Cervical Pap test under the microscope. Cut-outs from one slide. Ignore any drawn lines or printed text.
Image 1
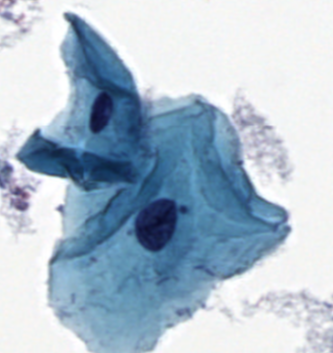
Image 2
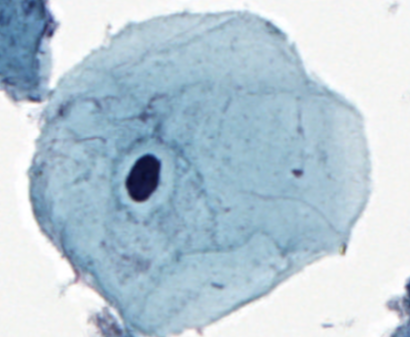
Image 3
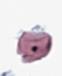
Image 1: intermediate squamous cell(s)
Image 2: superficial squamous cell(s)
Image 3: superficial squamous cell(s)